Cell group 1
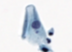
Papanicolaou-stained cervical cytology.
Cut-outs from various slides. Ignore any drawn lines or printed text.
Atypical squamous cells of undetermined significance (ASC-US).
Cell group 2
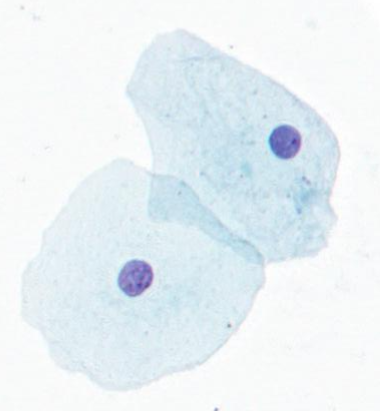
Seen here: intermediate squamous cell(s) (category: normal cellular component).
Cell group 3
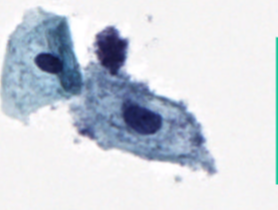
Intermediate squamous cell(s).
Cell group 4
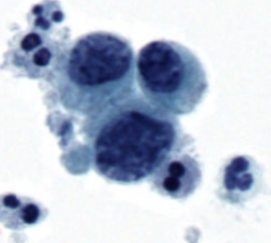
Seen here: HSIL (category: epithelial cell abnormality, squamous).
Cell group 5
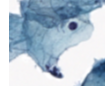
This shows squamous cell(s) with a perinuclear halo.
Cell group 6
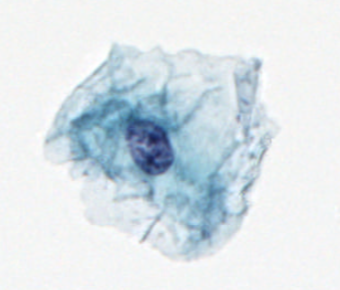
Seen here: intermediate squamous cell(s) (category: normal cellular component).
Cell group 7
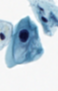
Read as atypical squamous cells of undetermined significance (ASC-US).
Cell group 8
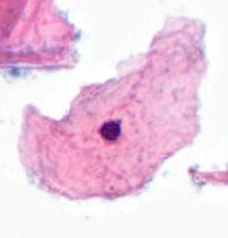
The finding here is superficial squamous cell(s).